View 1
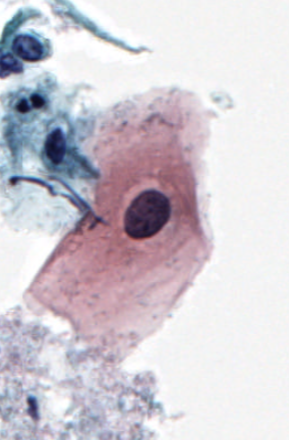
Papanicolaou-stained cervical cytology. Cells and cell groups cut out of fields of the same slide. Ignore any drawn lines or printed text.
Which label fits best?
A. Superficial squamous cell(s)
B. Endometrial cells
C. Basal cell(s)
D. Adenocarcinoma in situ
A. Superficial squamous cell(s)
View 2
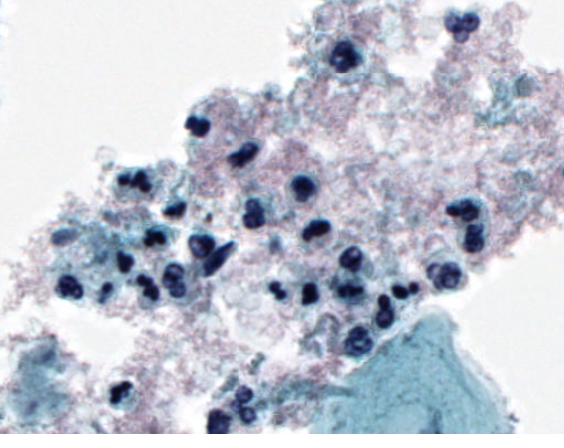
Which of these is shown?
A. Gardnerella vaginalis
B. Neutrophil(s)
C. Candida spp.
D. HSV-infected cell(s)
B. Neutrophil(s)
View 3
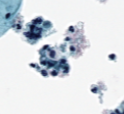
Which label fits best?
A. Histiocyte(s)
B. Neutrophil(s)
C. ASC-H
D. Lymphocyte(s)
B. Neutrophil(s)